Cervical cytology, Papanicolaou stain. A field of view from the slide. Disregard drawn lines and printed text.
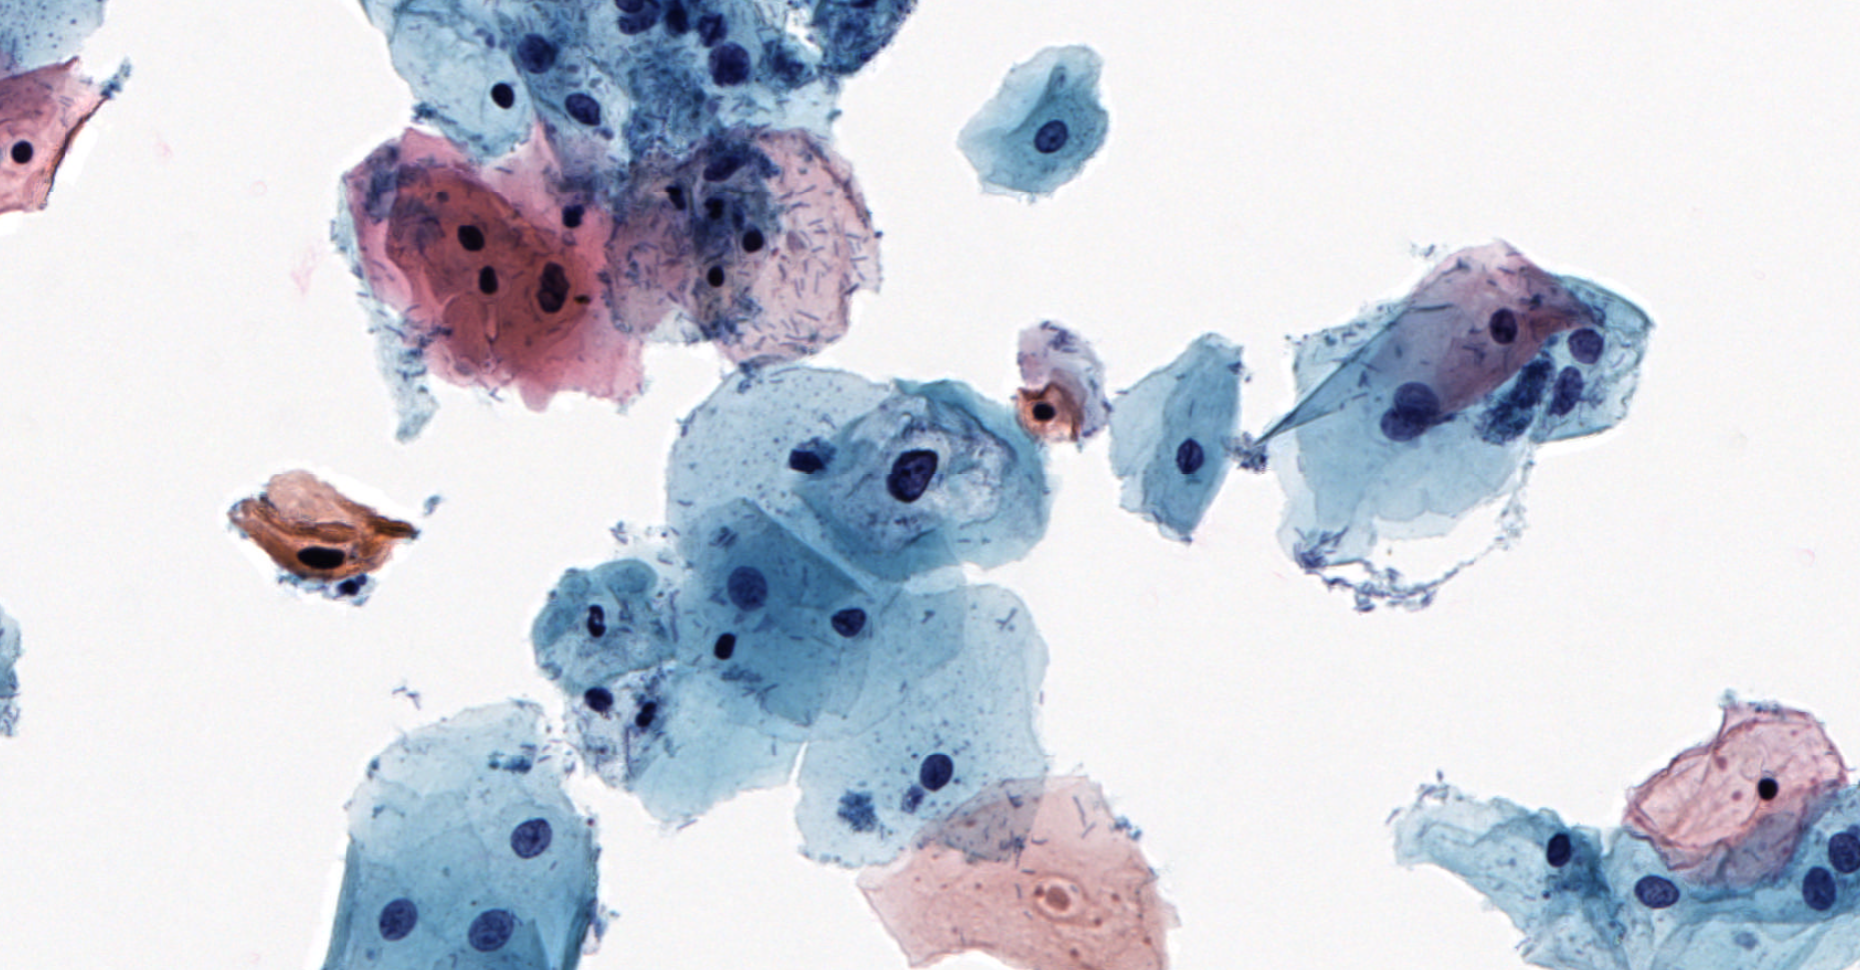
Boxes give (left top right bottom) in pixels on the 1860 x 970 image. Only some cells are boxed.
- (715 307 1130 615): low-grade squamous intraepithelial lesion (LSIL)